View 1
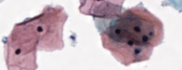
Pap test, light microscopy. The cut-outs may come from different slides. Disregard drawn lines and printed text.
Finding: superficial squamous cell(s)
Category: normal cellular component
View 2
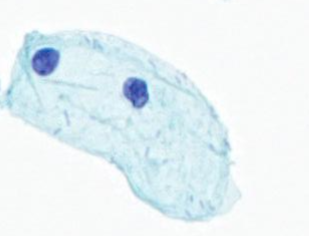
Finding: superficial squamous cell(s)
Category: normal cellular component
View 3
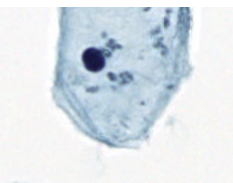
Finding: superficial squamous cell(s)
Category: normal cellular component
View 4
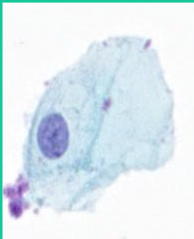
Finding: intermediate squamous cell(s)
Category: normal cellular component
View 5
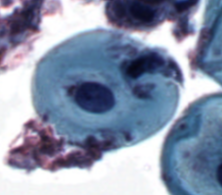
Finding: squamous metaplasia
Category: non-neoplastic finding
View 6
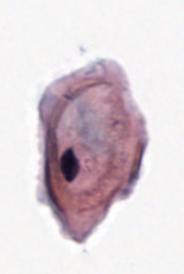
Finding: superficial squamous cell(s)
Category: normal cellular component